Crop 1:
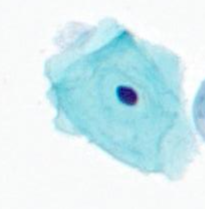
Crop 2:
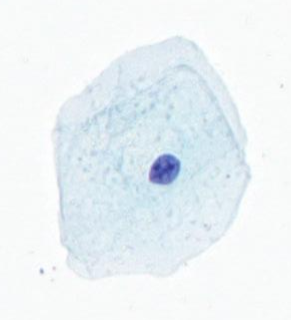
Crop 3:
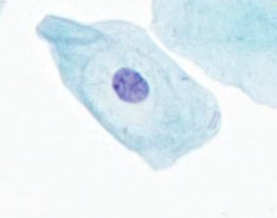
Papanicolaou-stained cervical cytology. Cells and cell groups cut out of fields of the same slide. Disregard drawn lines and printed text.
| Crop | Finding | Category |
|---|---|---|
| 1 | superficial squamous cell(s) | normal cellular component |
| 2 | intermediate squamous cell(s) | normal cellular component |
| 3 | intermediate squamous cell(s) | normal cellular component |